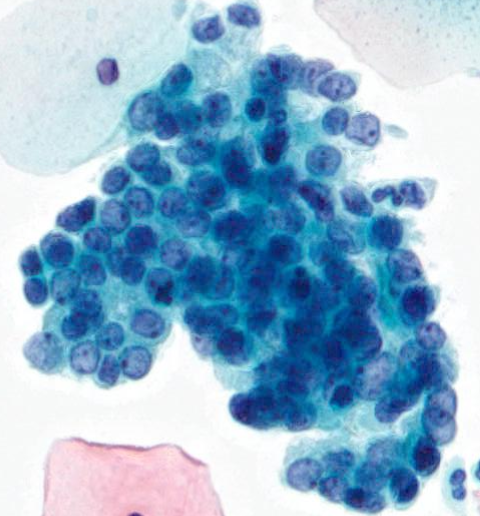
Papanicolaou-stained cervical cytology.
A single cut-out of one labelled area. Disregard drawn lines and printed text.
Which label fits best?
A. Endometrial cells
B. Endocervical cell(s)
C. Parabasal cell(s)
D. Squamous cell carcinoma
B. Endocervical cell(s)